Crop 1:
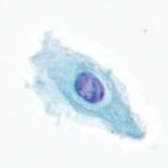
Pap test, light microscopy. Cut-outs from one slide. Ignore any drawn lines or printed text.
This shows parabasal cell(s).
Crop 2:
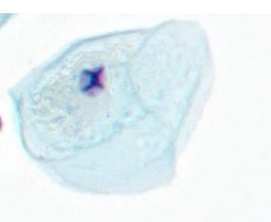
Interpretation: intermediate squamous cell(s).
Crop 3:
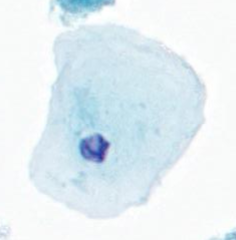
Interpretation: intermediate squamous cell(s).